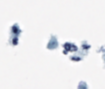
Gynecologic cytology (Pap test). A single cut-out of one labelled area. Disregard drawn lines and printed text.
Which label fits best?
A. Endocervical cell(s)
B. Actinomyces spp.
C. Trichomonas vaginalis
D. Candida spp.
C. Trichomonas vaginalis